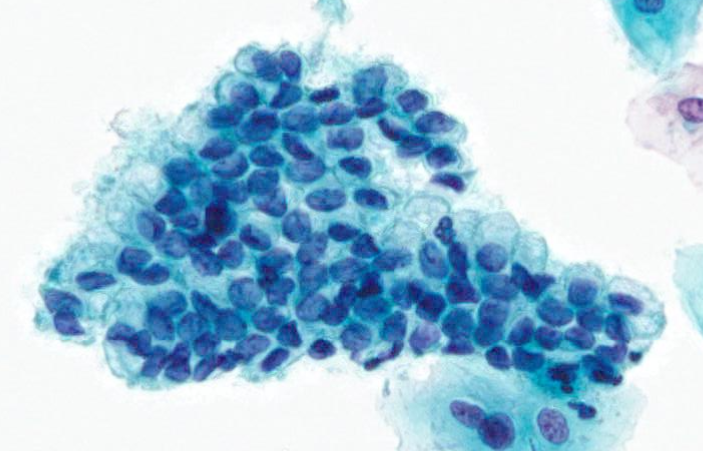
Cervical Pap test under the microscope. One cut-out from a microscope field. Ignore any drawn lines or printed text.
This shows endocervical glandular cell(s).